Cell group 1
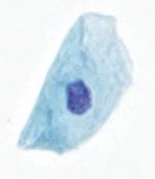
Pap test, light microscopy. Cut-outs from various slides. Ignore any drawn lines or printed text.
Finding: intermediate squamous cell(s)
Category: normal cellular component
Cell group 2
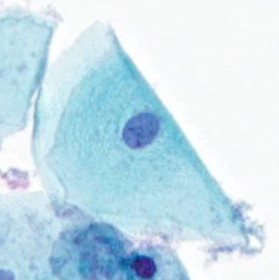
Finding: intermediate squamous cell(s)
Category: normal cellular component
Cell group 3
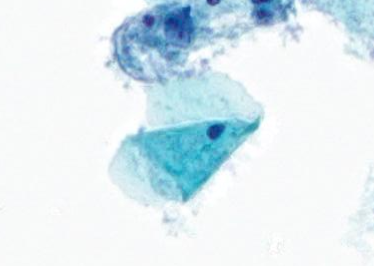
Finding: superficial squamous cell(s)
Category: normal cellular component
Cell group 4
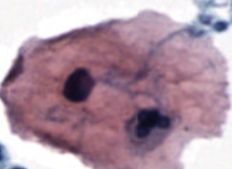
Finding: superficial squamous cell(s)
Category: normal cellular component
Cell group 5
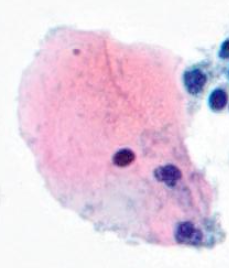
Finding: superficial squamous cell(s)
Category: normal cellular component